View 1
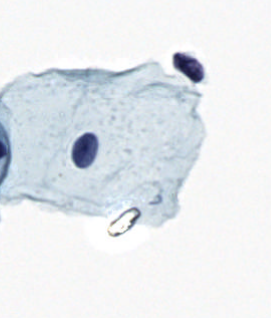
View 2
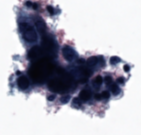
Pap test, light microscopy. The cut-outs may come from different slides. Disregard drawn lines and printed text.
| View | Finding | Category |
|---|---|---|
| 1 | superficial squamous cell(s) | normal cellular component |
| 2 | cell(s) infected with herpes simplex virus (HSV) | organism |